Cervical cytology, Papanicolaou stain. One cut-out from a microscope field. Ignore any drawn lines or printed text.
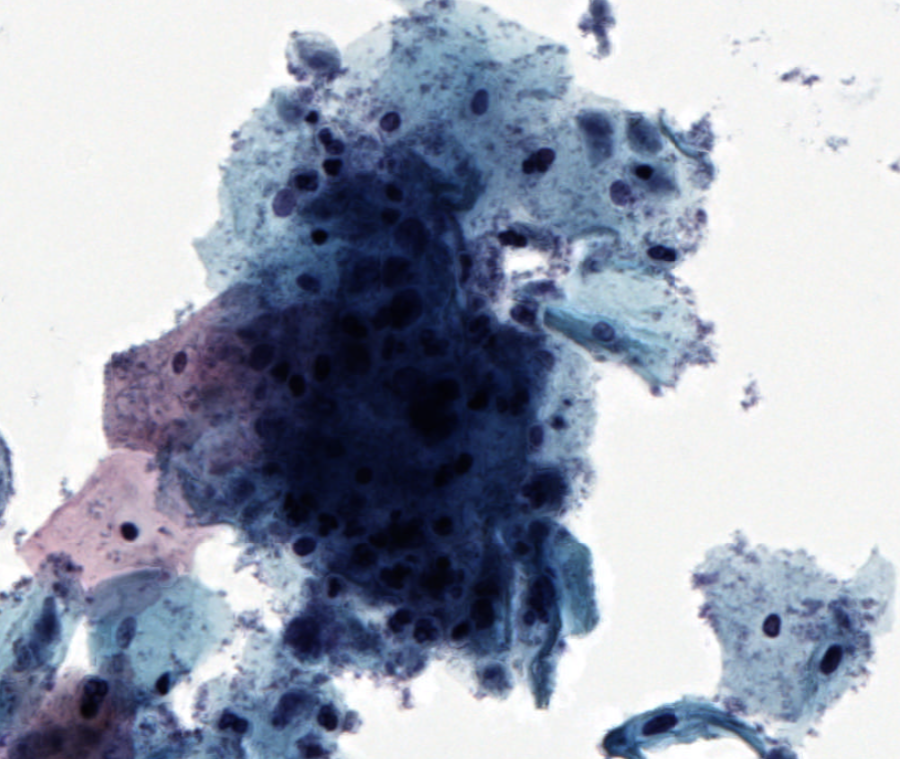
The finding here is Gardnerella vaginalis.